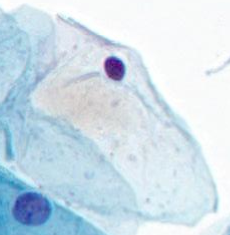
Cervical cytology, Papanicolaou stain.
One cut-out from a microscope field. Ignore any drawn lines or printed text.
{"finding": "intermediate squamous cell(s)", "category": "normal cellular component"}